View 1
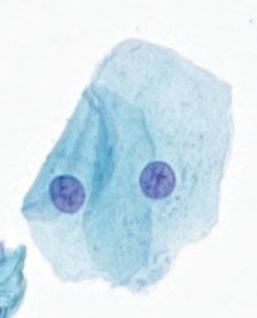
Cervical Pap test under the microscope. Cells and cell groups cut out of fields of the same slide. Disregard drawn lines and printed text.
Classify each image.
The finding here is intermediate squamous cell(s).
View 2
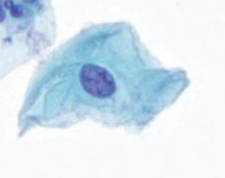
This shows intermediate squamous cell(s).
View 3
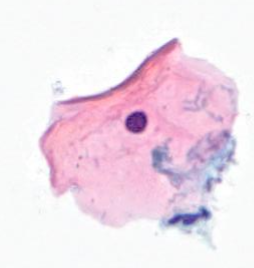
The finding here is superficial squamous cell(s).